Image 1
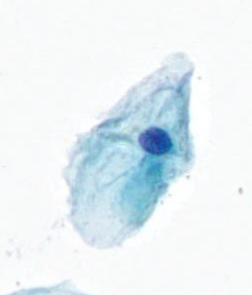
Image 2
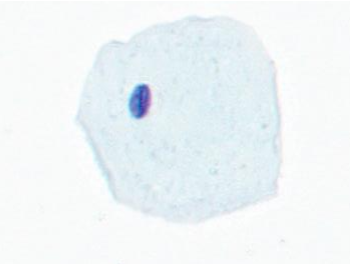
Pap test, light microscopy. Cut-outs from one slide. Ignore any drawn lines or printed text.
Image 1: intermediate squamous cell(s)
Image 2: intermediate squamous cell(s)